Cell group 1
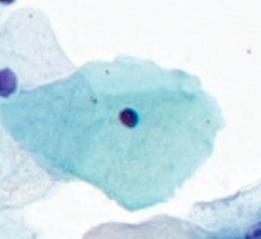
Cervical cytology, Papanicolaou stain.
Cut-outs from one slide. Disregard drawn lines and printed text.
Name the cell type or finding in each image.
Superficial squamous cell(s).
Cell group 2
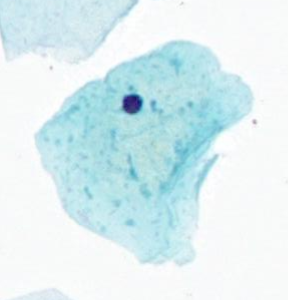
Seen here: superficial squamous cell(s) (category: normal cellular component).
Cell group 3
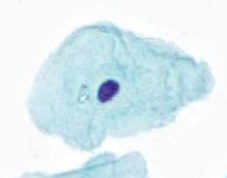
The finding here is superficial squamous cell(s).